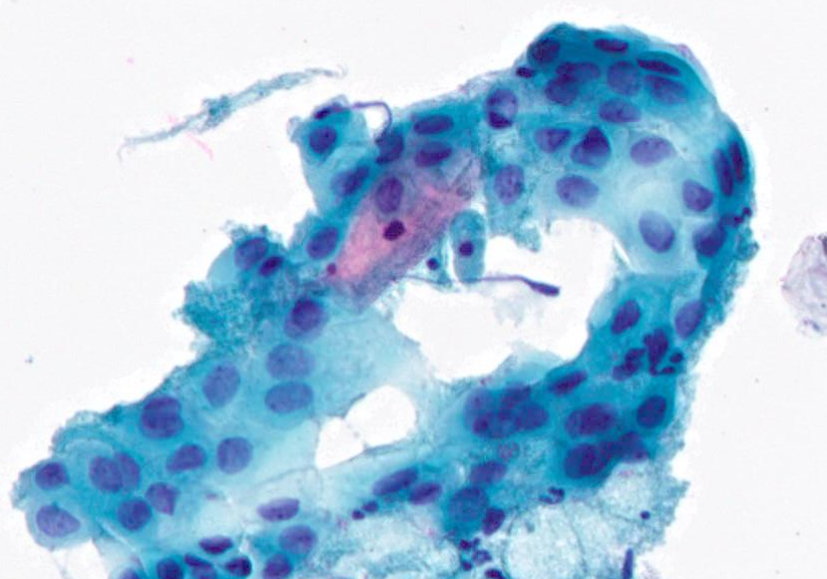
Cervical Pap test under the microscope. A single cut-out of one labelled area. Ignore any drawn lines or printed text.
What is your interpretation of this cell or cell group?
Seen here: parabasal cell(s) (category: normal cellular component).